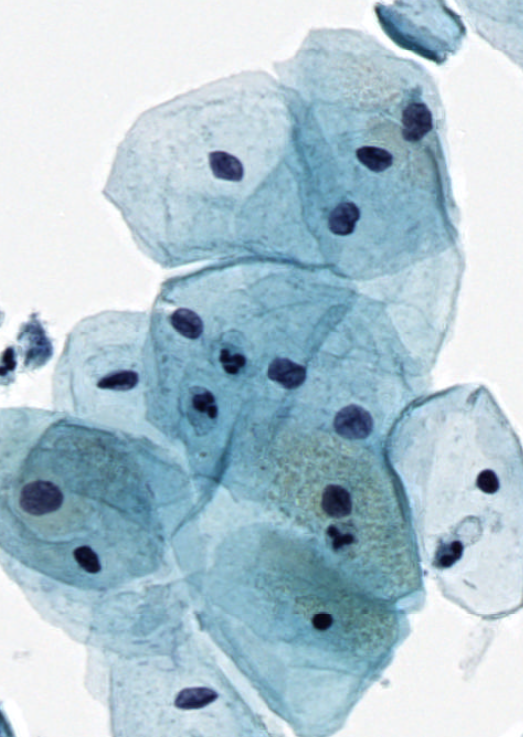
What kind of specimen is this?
Pap test, light microscopy.
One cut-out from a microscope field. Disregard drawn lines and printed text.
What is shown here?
This shows intermediate squamous cell(s).